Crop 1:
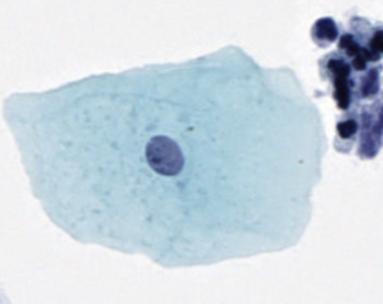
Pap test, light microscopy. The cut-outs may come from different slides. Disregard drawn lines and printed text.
Finding: intermediate squamous cell(s)
Category: normal cellular component
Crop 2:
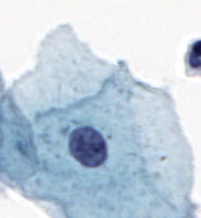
Finding: intermediate squamous cell(s)
Category: normal cellular component
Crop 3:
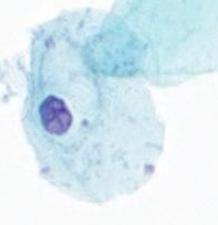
Finding: shift in flora suggestive of bacterial vaginosis
Category: organism
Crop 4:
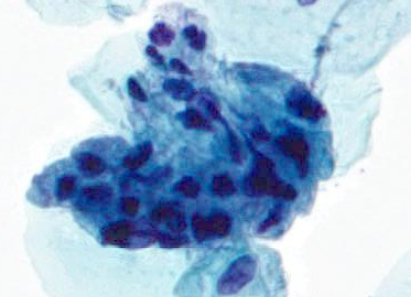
Finding: endocervical cell(s)
Category: normal cellular component
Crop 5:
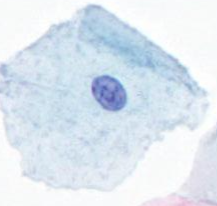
Finding: intermediate squamous cell(s)
Category: normal cellular component